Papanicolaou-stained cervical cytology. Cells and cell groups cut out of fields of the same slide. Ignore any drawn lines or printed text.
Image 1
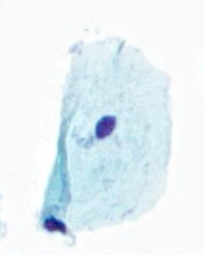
{"finding": "superficial squamous cell(s)", "category": "normal cellular component"}
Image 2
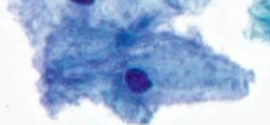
{"finding": "Gardnerella vaginalis", "category": "organism"}
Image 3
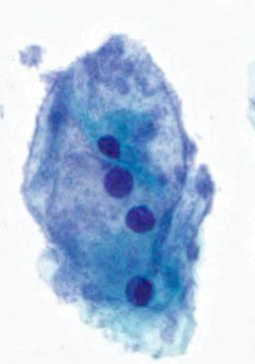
{"finding": "Gardnerella vaginalis", "category": "organism"}
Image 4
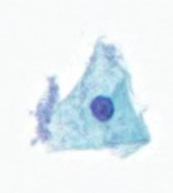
{"finding": "intermediate squamous cell(s)", "category": "normal cellular component"}
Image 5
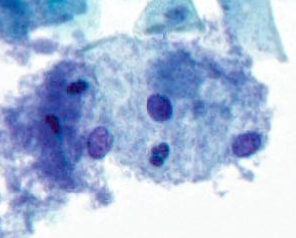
{"finding": "Gardnerella vaginalis", "category": "organism"}
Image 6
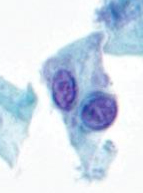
{"finding": "squamous metaplasia", "category": "non-neoplastic finding"}